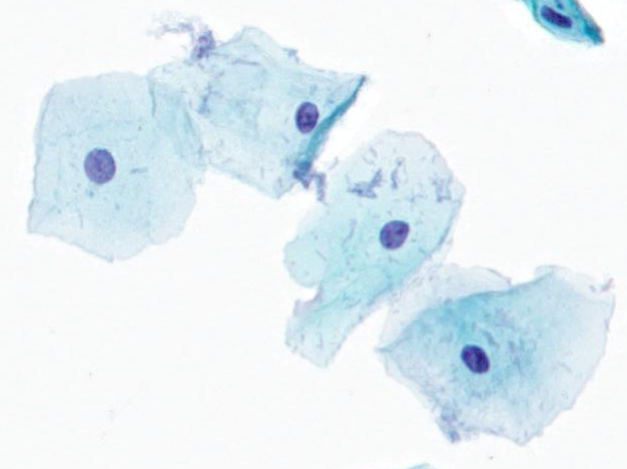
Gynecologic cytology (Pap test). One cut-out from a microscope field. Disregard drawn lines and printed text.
{"finding": "intermediate squamous cell(s)", "category": "normal cellular component"}